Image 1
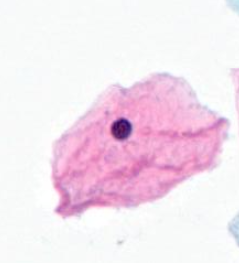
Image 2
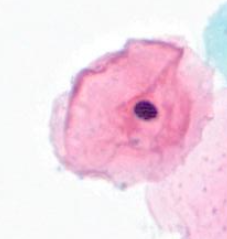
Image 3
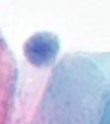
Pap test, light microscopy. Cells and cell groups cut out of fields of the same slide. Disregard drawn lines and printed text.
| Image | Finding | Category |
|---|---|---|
| 1 | superficial squamous cell(s) | normal cellular component |
| 2 | superficial squamous cell(s) | normal cellular component |
| 3 | Trichomonas vaginalis | organism |